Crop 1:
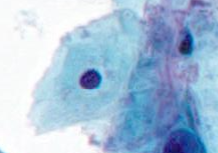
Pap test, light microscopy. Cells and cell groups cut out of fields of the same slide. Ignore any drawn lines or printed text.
Read as superficial squamous cell(s).
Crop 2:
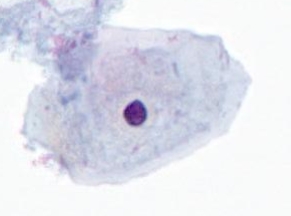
Read as superficial squamous cell(s).